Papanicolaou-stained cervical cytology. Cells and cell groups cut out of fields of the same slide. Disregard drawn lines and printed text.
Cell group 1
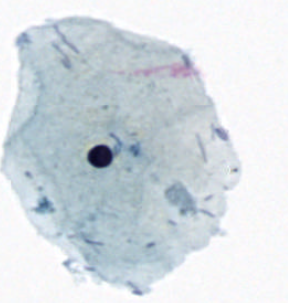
This shows superficial squamous cell(s).
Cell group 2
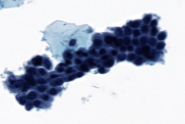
The finding here is endocervical glandular cell(s).
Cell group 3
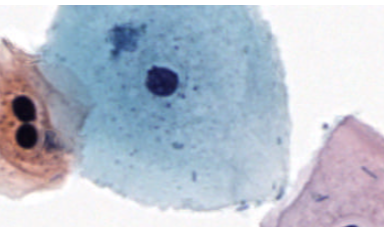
Seen here: superficial squamous cell(s) (category: normal cellular component).